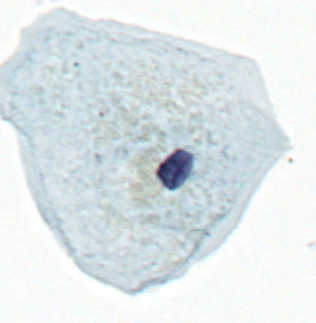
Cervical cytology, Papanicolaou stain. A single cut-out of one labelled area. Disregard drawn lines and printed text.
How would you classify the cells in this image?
Interpretation: intermediate squamous cell(s).